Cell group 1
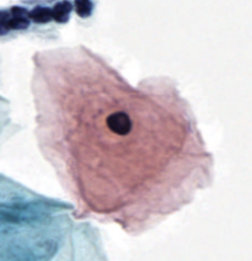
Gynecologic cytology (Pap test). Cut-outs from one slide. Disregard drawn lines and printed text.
Finding: superficial squamous cell(s)
Category: normal cellular component
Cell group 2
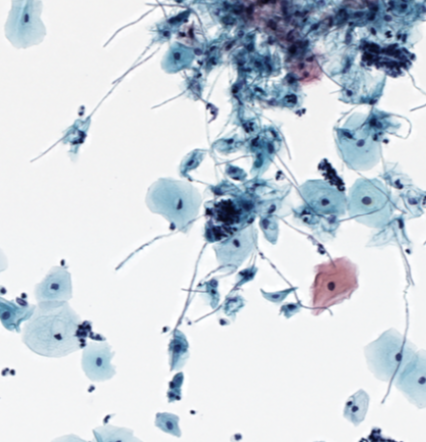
Finding: fungal organisms morphologically consistent with Candida spp.
Category: organism
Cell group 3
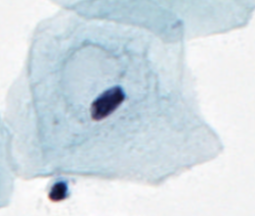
Finding: superficial squamous cell(s)
Category: normal cellular component
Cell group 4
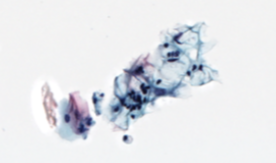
Finding: fungal organisms morphologically consistent with Candida spp.
Category: organism
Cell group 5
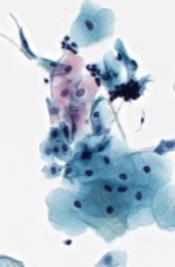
Finding: fungal organisms morphologically consistent with Candida spp.
Category: organism
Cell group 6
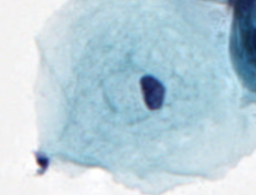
Finding: superficial squamous cell(s)
Category: normal cellular component
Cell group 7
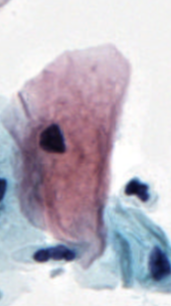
Finding: superficial squamous cell(s)
Category: normal cellular component
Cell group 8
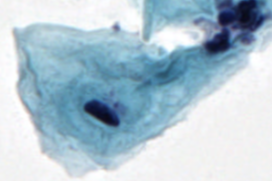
Finding: superficial squamous cell(s)
Category: normal cellular component